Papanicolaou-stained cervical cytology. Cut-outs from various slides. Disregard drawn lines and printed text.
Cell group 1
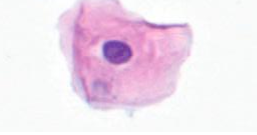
{"finding": "keratotic change", "category": "non-neoplastic finding"}
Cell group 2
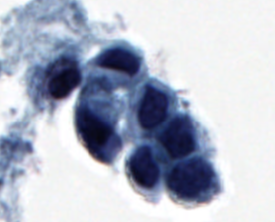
{"finding": "ASC-H", "category": "epithelial cell abnormality, squamous"}
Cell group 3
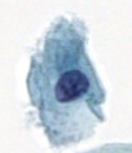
{"finding": "intermediate squamous cell(s)", "category": "normal cellular component"}
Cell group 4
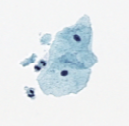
{"finding": "intermediate squamous cell(s)", "category": "normal cellular component"}
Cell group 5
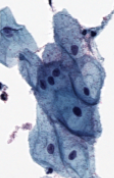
{"finding": "intermediate squamous cell(s)", "category": "normal cellular component"}